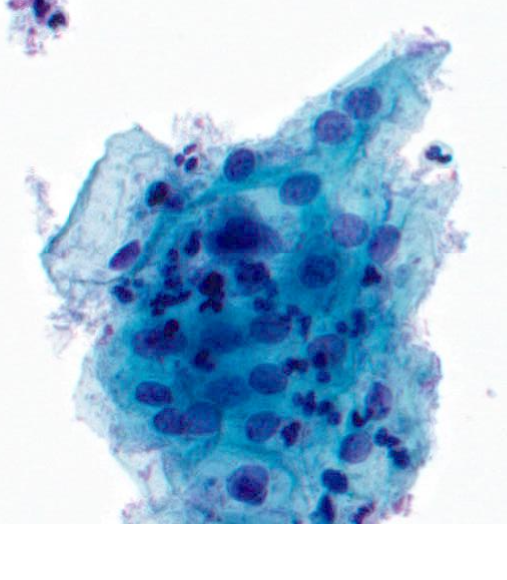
Gynecologic cytology (Pap test).
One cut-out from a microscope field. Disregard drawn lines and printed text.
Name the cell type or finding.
Parabasal cell(s). Category: normal cellular component.